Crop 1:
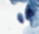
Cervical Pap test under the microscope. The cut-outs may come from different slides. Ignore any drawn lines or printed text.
The finding here is Trichomonas vaginalis.
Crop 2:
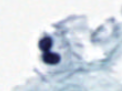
The finding here is polymorphonuclear neutrophil(s).